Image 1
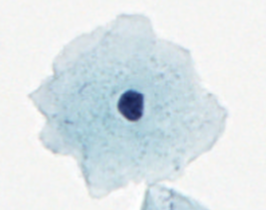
Gynecologic cytology (Pap test).
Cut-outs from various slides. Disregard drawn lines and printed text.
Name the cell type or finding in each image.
This shows intermediate squamous cell(s).
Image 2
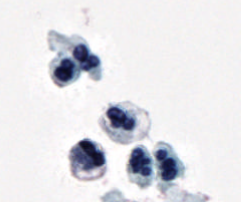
The finding here is neutrophil(s).
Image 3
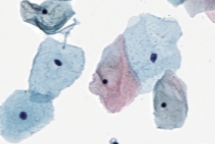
This shows superficial squamous cell(s).
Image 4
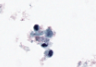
Seen here: Trichomonas vaginalis (category: organism).
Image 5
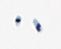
This shows neutrophil(s).
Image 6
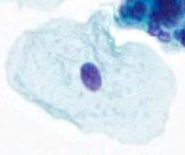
The finding here is intermediate squamous cell(s).